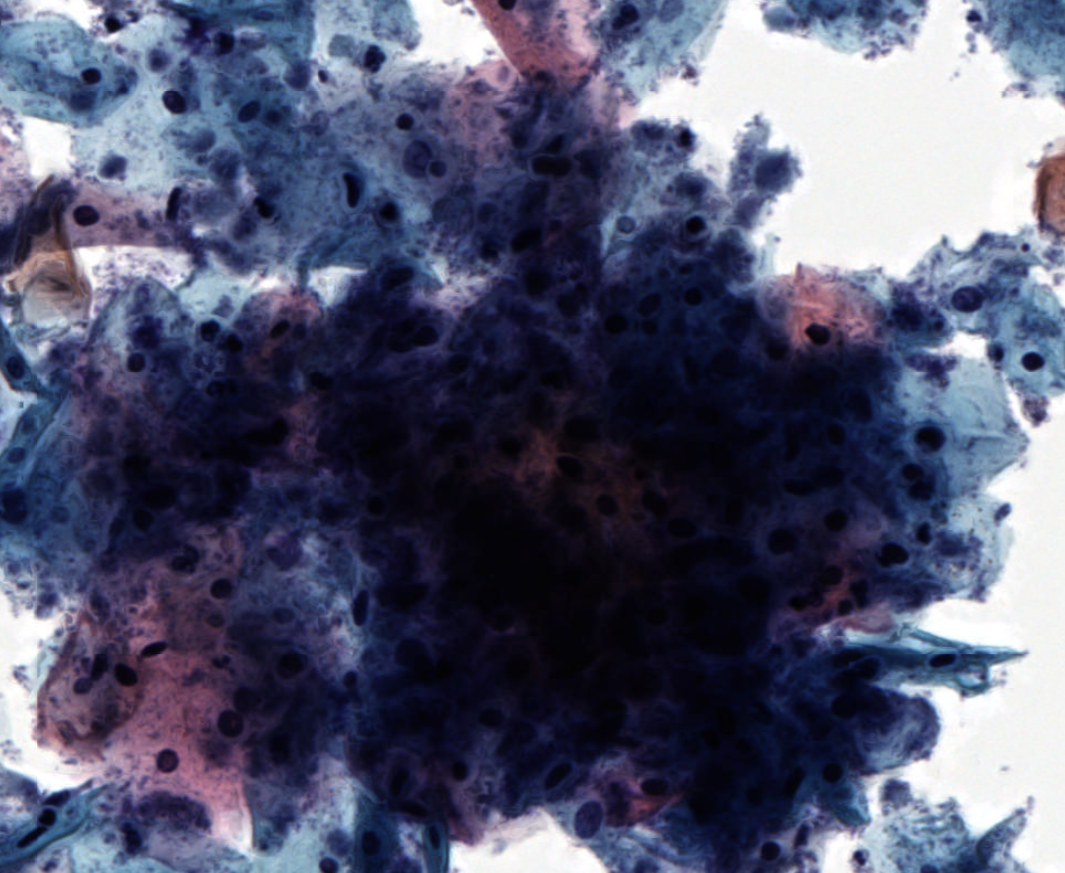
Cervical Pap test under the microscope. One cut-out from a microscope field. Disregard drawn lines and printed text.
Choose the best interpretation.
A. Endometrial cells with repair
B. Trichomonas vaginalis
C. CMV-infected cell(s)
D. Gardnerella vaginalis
D. Gardnerella vaginalis